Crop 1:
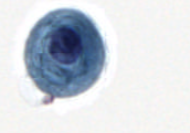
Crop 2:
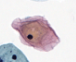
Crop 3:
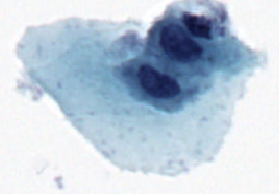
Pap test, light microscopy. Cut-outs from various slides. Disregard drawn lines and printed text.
Crop 1: squamous metaplasia
Crop 2: superficial squamous cell(s)
Crop 3: ASC-H